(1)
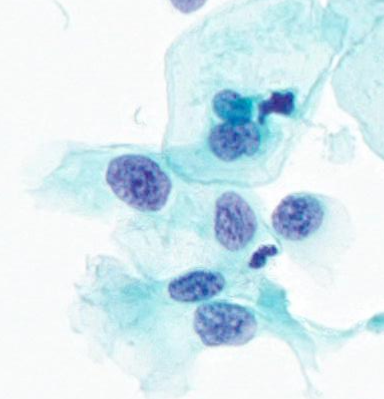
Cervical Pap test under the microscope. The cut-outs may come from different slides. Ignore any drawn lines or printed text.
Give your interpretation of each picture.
Interpretation: atypical squamous cells, cannot exclude HSIL (ASC-H).
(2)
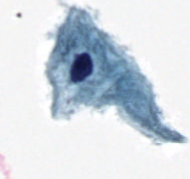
Interpretation: superficial squamous cell(s).
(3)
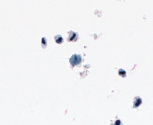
The finding here is Trichomonas vaginalis.
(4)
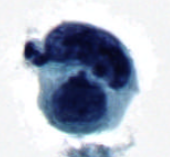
Read as high-grade squamous intraepithelial lesion (HSIL).
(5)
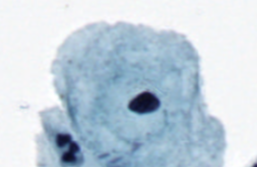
Seen here: superficial squamous cell(s) (category: normal cellular component).
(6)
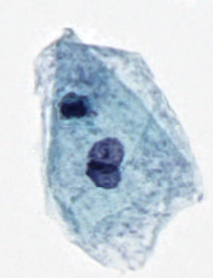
This shows intermediate squamous cell(s).
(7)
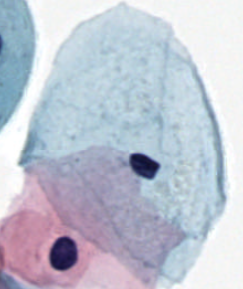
Interpretation: superficial squamous cell(s).
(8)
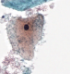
Superficial squamous cell(s). Category: normal cellular component.